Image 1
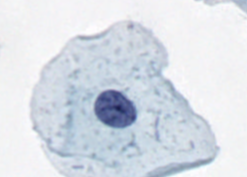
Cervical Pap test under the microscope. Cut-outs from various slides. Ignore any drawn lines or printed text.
Seen here: intermediate squamous cell(s) (category: normal cellular component).
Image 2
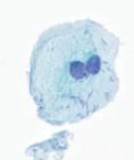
Intermediate squamous cell(s). Category: normal cellular component.
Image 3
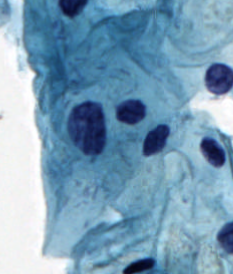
Squamous cell(s) with repair.
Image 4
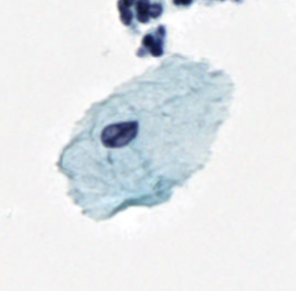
Interpretation: intermediate squamous cell(s).
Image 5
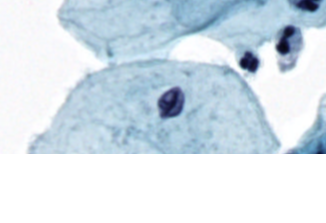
Intermediate squamous cell(s). Category: normal cellular component.
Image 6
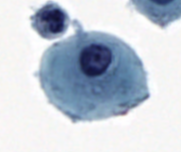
This shows squamous metaplasia.
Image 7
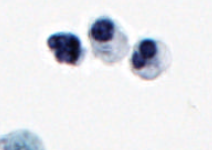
The finding here is neutrophil(s).
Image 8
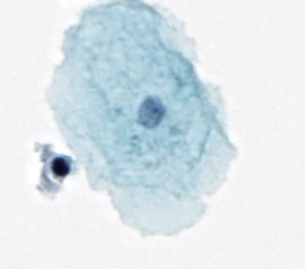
Interpretation: intermediate squamous cell(s).